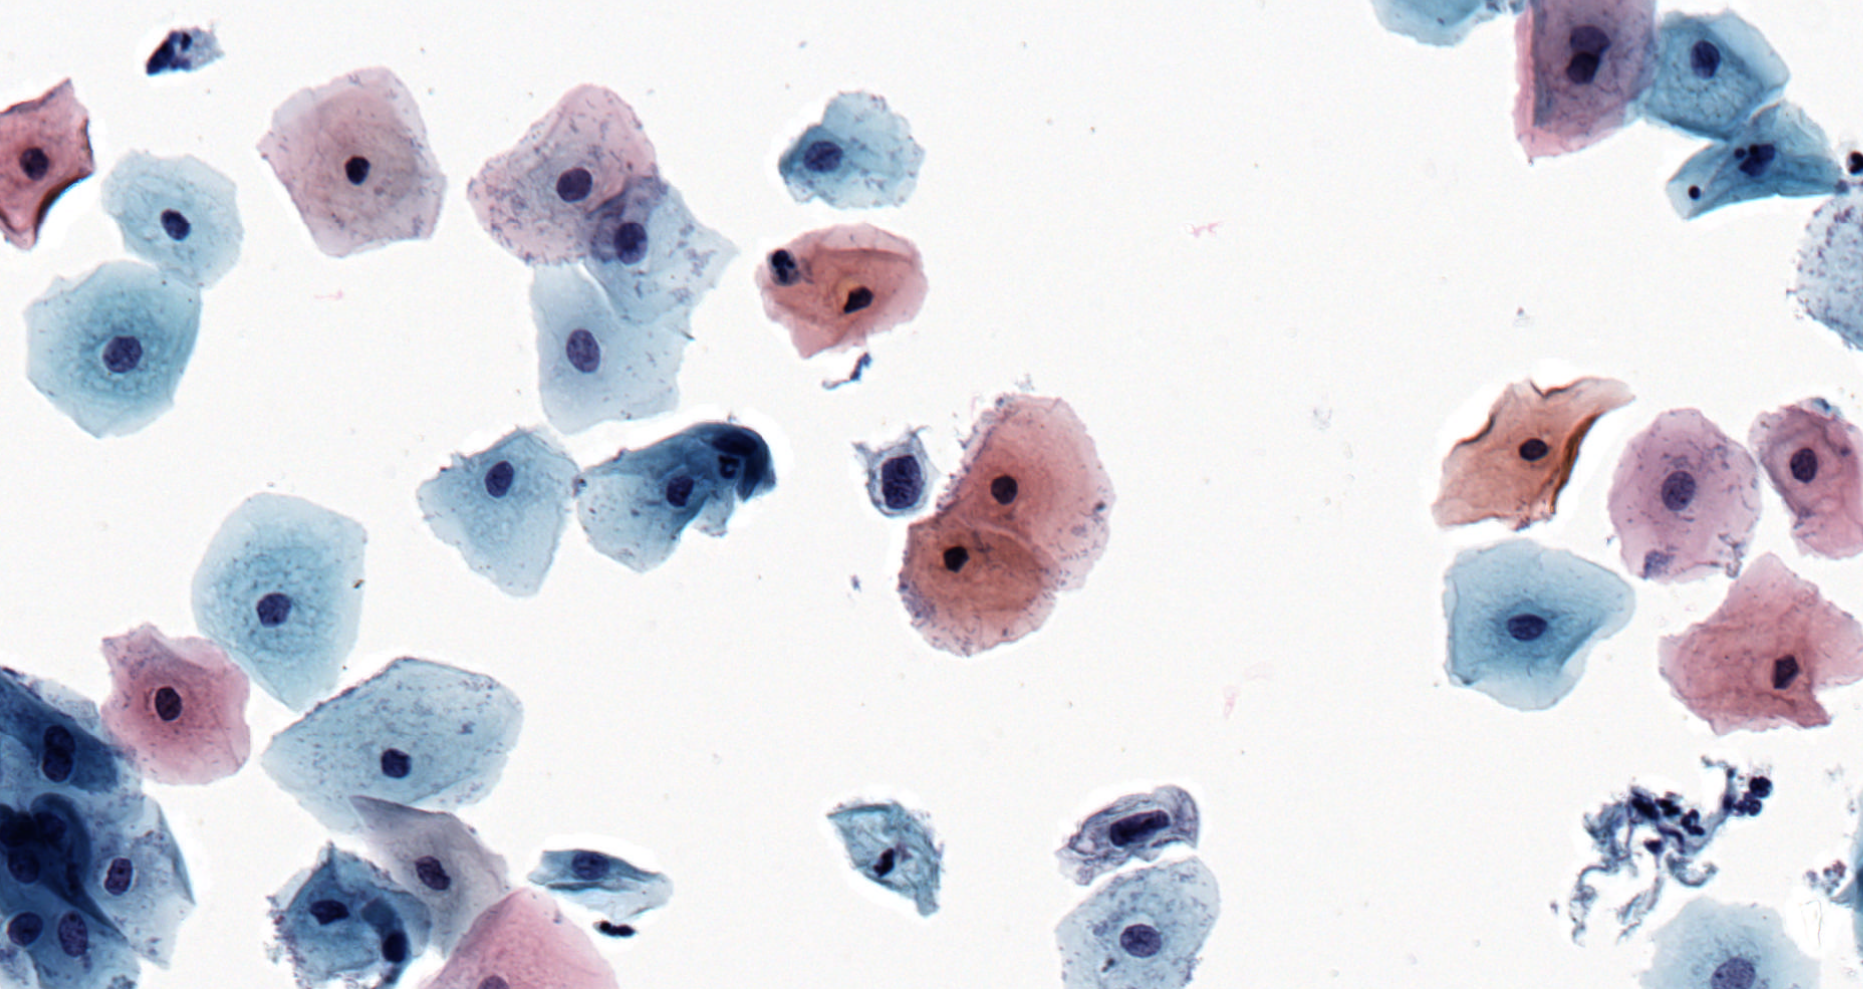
Cervical cytology, Papanicolaou stain.
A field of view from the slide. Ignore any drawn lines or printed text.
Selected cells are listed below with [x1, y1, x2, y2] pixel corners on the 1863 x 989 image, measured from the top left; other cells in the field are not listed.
Superficial squamous cell(s) at [237, 64, 480, 271]
Superficial squamous cell(s) at [718, 190, 959, 384]
High-grade squamous intraepithelial lesion (HSIL) at [841, 427, 965, 539]
Superficial squamous cell(s) at [897, 386, 1134, 660]
LSIL at [1024, 763, 1230, 885]
Superficial squamous cell(s) at [1396, 320, 1659, 538]
Superficial squamous cell(s) at [1658, 537, 1863, 777]